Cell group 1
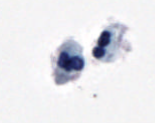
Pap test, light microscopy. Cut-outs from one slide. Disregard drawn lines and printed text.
Finding: polymorphonuclear neutrophil(s)
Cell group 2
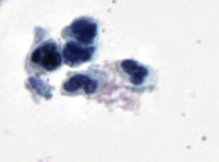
Finding: polymorphonuclear neutrophil(s)
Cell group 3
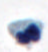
Finding: polymorphonuclear neutrophil(s)
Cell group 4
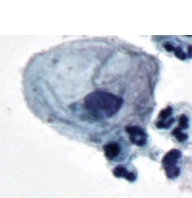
Finding: intermediate squamous cell(s)
Category: normal cellular component
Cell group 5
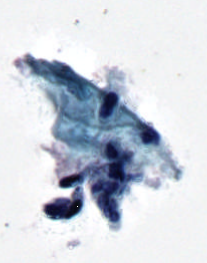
Finding: intermediate squamous cell(s)
Category: normal cellular component
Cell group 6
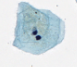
Finding: intermediate squamous cell(s)
Category: normal cellular component